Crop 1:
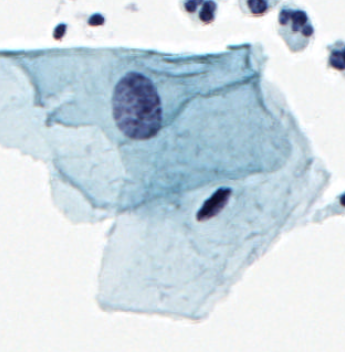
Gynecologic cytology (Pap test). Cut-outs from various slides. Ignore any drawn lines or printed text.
Interpretation: ASC-US.
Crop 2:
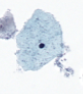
The finding here is superficial squamous cell(s).
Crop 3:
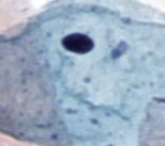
This shows superficial squamous cell(s).
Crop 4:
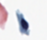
The finding here is ASC-H.